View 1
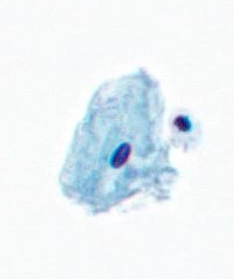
Cervical Pap test under the microscope.
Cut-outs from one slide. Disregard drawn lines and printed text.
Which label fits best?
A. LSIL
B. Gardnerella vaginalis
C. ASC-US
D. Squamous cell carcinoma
B. Gardnerella vaginalis
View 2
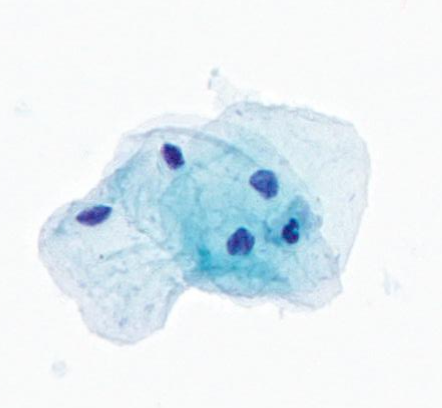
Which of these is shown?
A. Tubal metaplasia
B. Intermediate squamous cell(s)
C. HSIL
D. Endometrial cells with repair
B. Intermediate squamous cell(s)
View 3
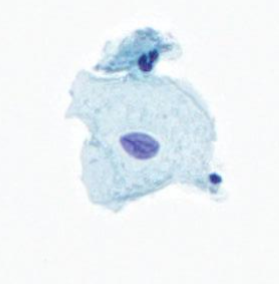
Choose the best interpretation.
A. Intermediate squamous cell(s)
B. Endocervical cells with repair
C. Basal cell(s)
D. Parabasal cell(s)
A. Intermediate squamous cell(s)